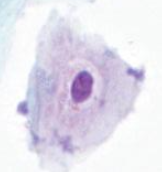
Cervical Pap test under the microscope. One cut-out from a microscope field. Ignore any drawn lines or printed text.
Atypical squamous cells of undetermined significance (ASC-US).